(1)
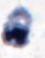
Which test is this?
Pap test, light microscopy.
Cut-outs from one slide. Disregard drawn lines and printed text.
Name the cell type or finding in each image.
This shows neutrophil(s).
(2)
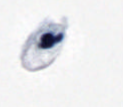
Read as neutrophil(s).
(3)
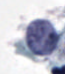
Histiocyte(s).
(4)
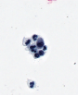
Neutrophil(s).
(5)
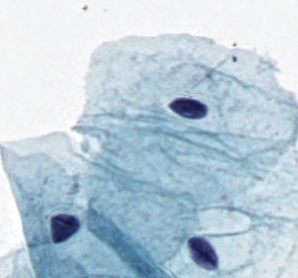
Interpretation: intermediate squamous cell(s).